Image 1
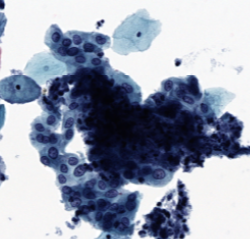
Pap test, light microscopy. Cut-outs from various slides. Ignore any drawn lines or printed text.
Squamous cell(s) with repair.
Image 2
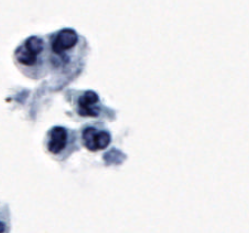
Interpretation: polymorphonuclear neutrophil(s).
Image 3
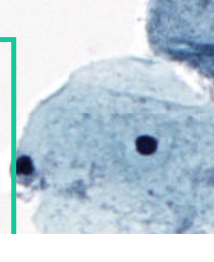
Seen here: superficial squamous cell(s) (category: normal cellular component).
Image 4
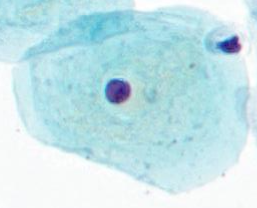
The finding here is superficial squamous cell(s).